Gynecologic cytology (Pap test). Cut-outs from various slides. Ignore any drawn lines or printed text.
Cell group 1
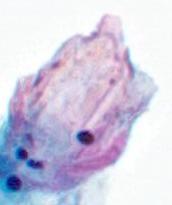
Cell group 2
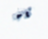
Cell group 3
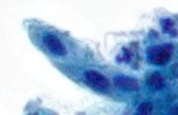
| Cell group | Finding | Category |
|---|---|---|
| 1 | superficial squamous cell(s) | normal cellular component |
| 2 | polymorphonuclear neutrophil(s) | - |
| 3 | ASC-H | epithelial cell abnormality, squamous |